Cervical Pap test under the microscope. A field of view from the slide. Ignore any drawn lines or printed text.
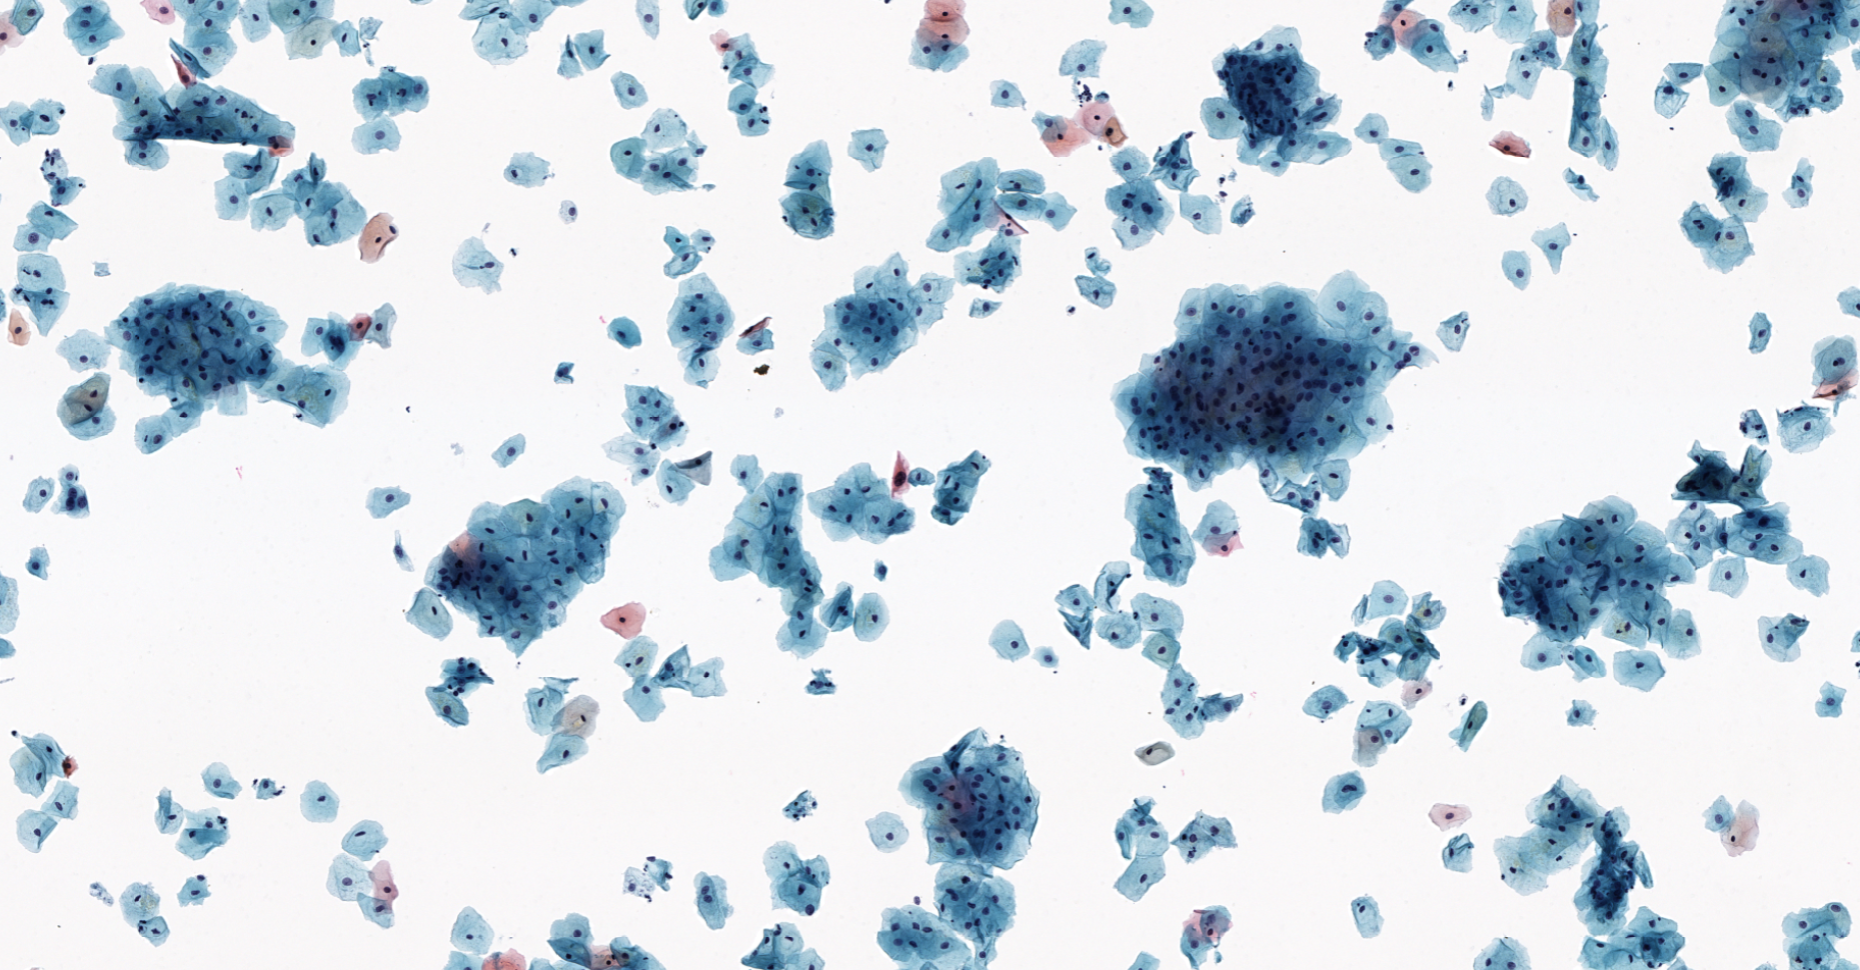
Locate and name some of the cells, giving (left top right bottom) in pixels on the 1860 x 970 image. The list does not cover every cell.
1. Low-grade squamous intraepithelial lesion (LSIL): (861 429 927 521)